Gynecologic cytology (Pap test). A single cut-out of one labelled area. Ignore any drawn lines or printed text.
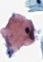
{"finding": "superficial squamous cell(s)", "category": "normal cellular component"}